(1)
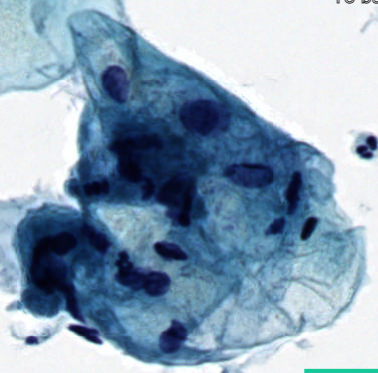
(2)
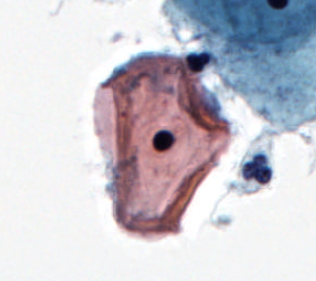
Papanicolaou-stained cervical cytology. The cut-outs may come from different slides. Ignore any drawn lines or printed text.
{"image_1": "intermediate squamous cell(s)", "image_2": "superficial squamous cell(s)"}